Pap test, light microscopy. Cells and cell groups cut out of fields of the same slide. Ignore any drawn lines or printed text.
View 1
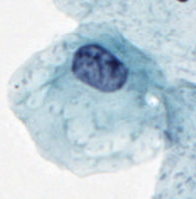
Read as intermediate squamous cell(s).
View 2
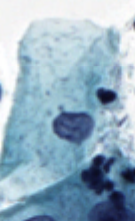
The finding here is intermediate squamous cell(s).